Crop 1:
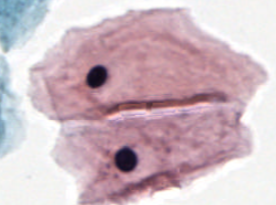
Papanicolaou-stained cervical cytology.
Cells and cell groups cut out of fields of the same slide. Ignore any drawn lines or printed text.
Finding: superficial squamous cell(s)
Category: normal cellular component
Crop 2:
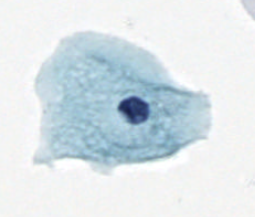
Finding: intermediate squamous cell(s)
Category: normal cellular component
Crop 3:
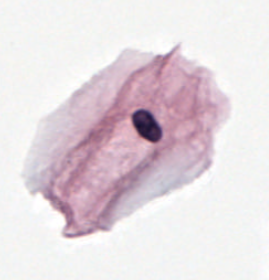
Finding: superficial squamous cell(s)
Category: normal cellular component
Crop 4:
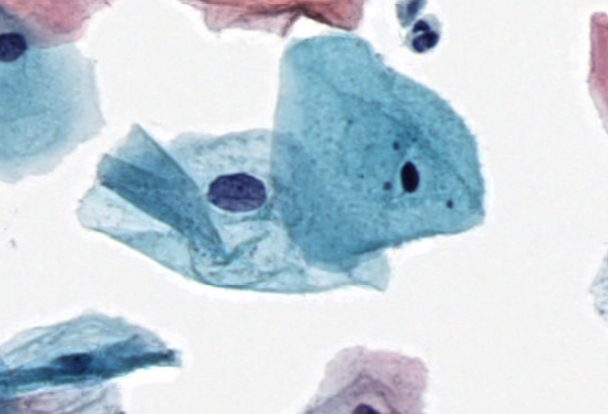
Finding: intermediate squamous cell(s)
Category: normal cellular component